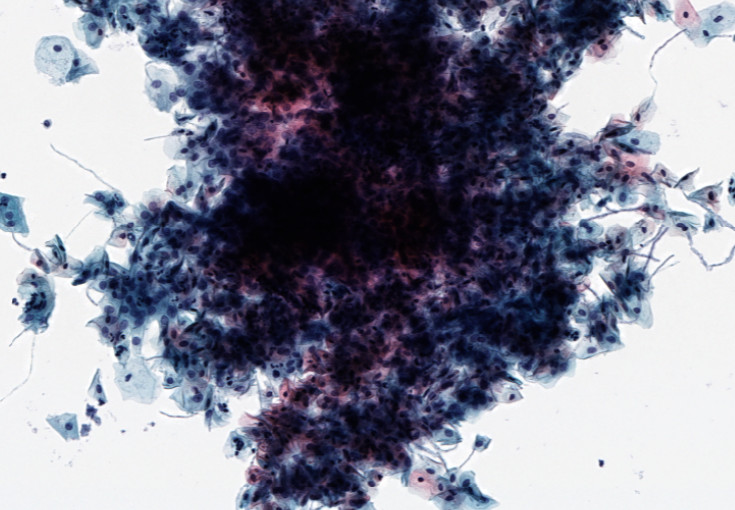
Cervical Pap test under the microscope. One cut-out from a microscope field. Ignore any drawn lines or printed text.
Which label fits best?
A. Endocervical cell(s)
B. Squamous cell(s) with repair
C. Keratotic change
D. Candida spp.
D. Candida spp.